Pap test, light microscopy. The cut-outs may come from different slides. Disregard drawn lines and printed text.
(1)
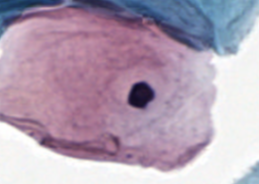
The finding here is superficial squamous cell(s).
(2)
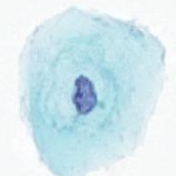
Seen here: intermediate squamous cell(s) (category: normal cellular component).
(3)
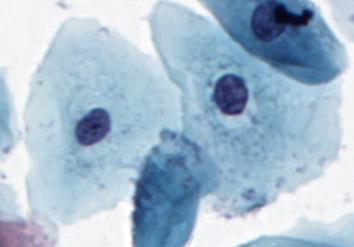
Interpretation: intermediate squamous cell(s).
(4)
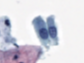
Read as endocervical glandular cell(s).
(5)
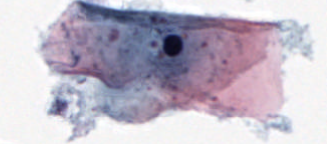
Superficial squamous cell(s). Category: normal cellular component.